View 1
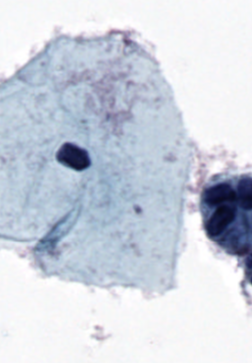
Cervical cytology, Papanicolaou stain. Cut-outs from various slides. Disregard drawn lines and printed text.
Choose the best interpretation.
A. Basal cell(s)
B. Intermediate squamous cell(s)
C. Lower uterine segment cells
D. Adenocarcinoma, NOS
B. Intermediate squamous cell(s)
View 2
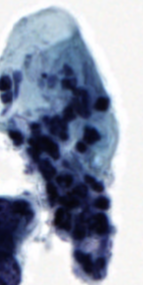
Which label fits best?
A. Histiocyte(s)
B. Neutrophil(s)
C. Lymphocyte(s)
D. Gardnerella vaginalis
B. Neutrophil(s)
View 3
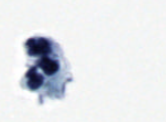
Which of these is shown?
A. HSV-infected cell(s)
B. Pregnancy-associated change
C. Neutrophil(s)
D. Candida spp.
C. Neutrophil(s)